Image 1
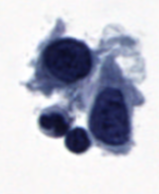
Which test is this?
Cervical cytology, Papanicolaou stain.
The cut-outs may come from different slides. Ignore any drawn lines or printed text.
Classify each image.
The finding here is HSIL.
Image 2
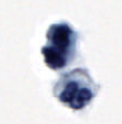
Neutrophil(s).
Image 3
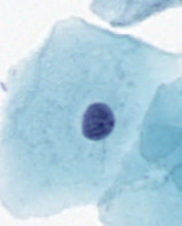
Interpretation: intermediate squamous cell(s).
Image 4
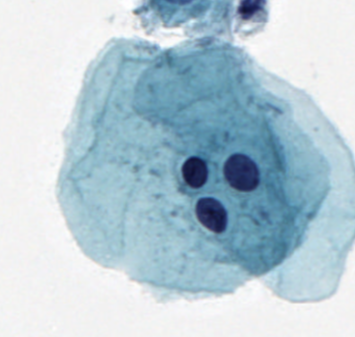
Intermediate squamous cell(s). Category: normal cellular component.
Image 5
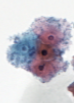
The finding here is Gardnerella vaginalis.